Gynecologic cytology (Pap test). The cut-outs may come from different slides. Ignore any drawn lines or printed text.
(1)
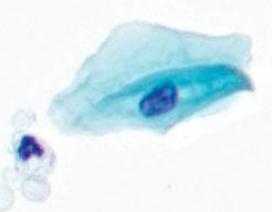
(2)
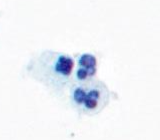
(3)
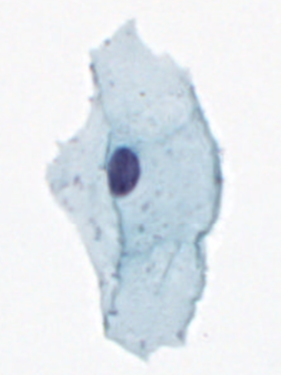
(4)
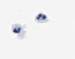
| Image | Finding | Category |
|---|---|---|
| 1 | intermediate squamous cell(s) | normal cellular component |
| 2 | polymorphonuclear neutrophil(s) | - |
| 3 | superficial squamous cell(s) | normal cellular component |
| 4 | polymorphonuclear neutrophil(s) | - |